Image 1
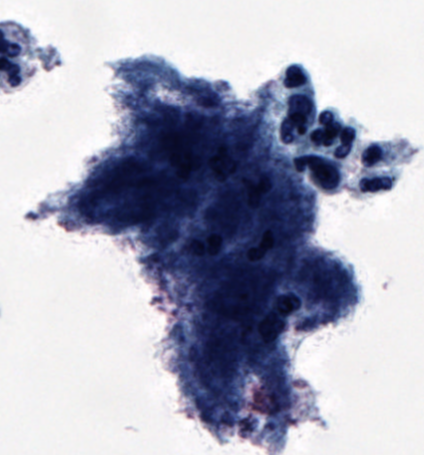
Papanicolaou-stained cervical cytology.
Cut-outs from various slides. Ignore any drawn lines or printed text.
The finding here is Actinomyces spp.
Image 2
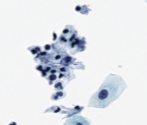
This shows neutrophil(s).
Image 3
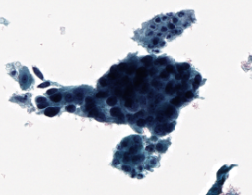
High-grade squamous intraepithelial lesion (HSIL). Category: epithelial cell abnormality, squamous.
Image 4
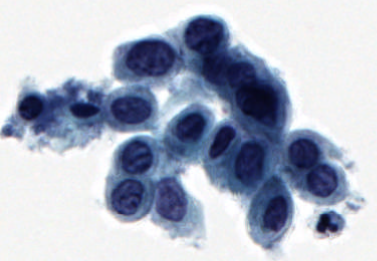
Seen here: high-grade squamous intraepithelial lesion (HSIL) (category: epithelial cell abnormality, squamous).
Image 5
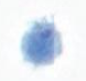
Trichomonas vaginalis.